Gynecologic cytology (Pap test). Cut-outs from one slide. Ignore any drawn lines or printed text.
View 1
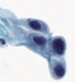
Finding: atypical squamous cells, cannot exclude HSIL (ASC-H)
Category: epithelial cell abnormality, squamous
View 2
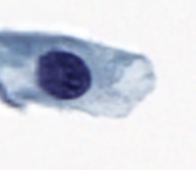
Finding: LSIL
Category: epithelial cell abnormality, squamous
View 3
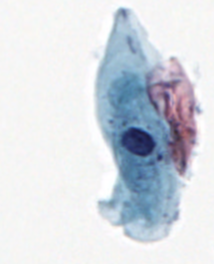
Finding: intermediate squamous cell(s)
Category: normal cellular component